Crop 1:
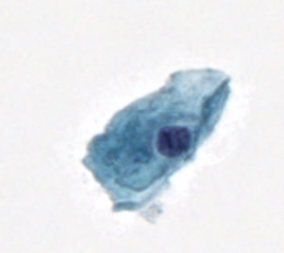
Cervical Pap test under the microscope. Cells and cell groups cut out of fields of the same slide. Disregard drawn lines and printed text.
Seen here: intermediate squamous cell(s) (category: normal cellular component).
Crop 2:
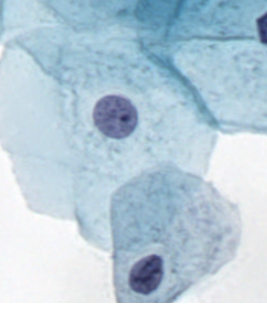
Interpretation: intermediate squamous cell(s).
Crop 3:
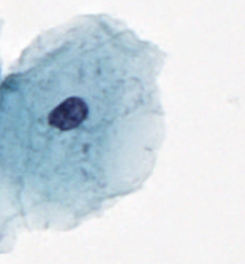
The finding here is intermediate squamous cell(s).
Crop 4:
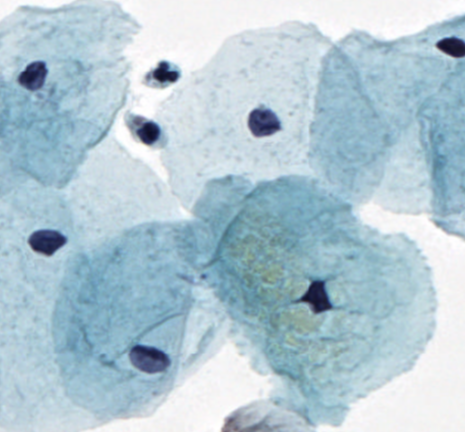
Seen here: intermediate squamous cell(s) (category: normal cellular component).
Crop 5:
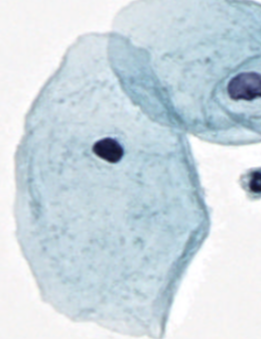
Superficial squamous cell(s).
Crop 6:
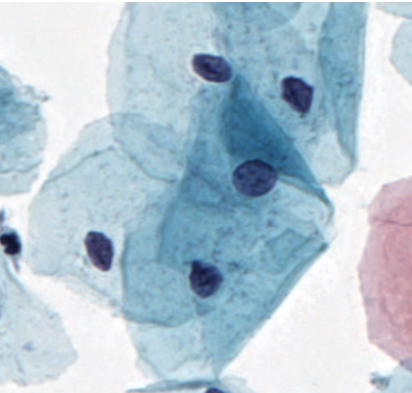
Intermediate squamous cell(s).